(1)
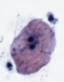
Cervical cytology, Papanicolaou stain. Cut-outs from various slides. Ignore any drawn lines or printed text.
Finding: superficial squamous cell(s)
Category: normal cellular component
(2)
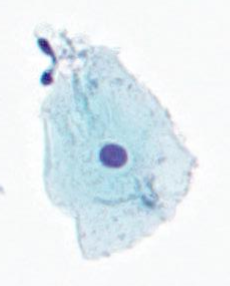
Finding: intermediate squamous cell(s)
Category: normal cellular component
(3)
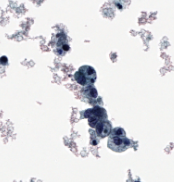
Finding: LSIL
Category: epithelial cell abnormality, squamous
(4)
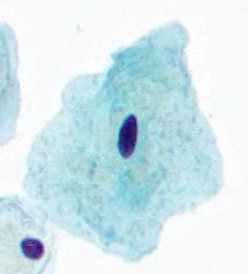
Finding: superficial squamous cell(s)
Category: normal cellular component